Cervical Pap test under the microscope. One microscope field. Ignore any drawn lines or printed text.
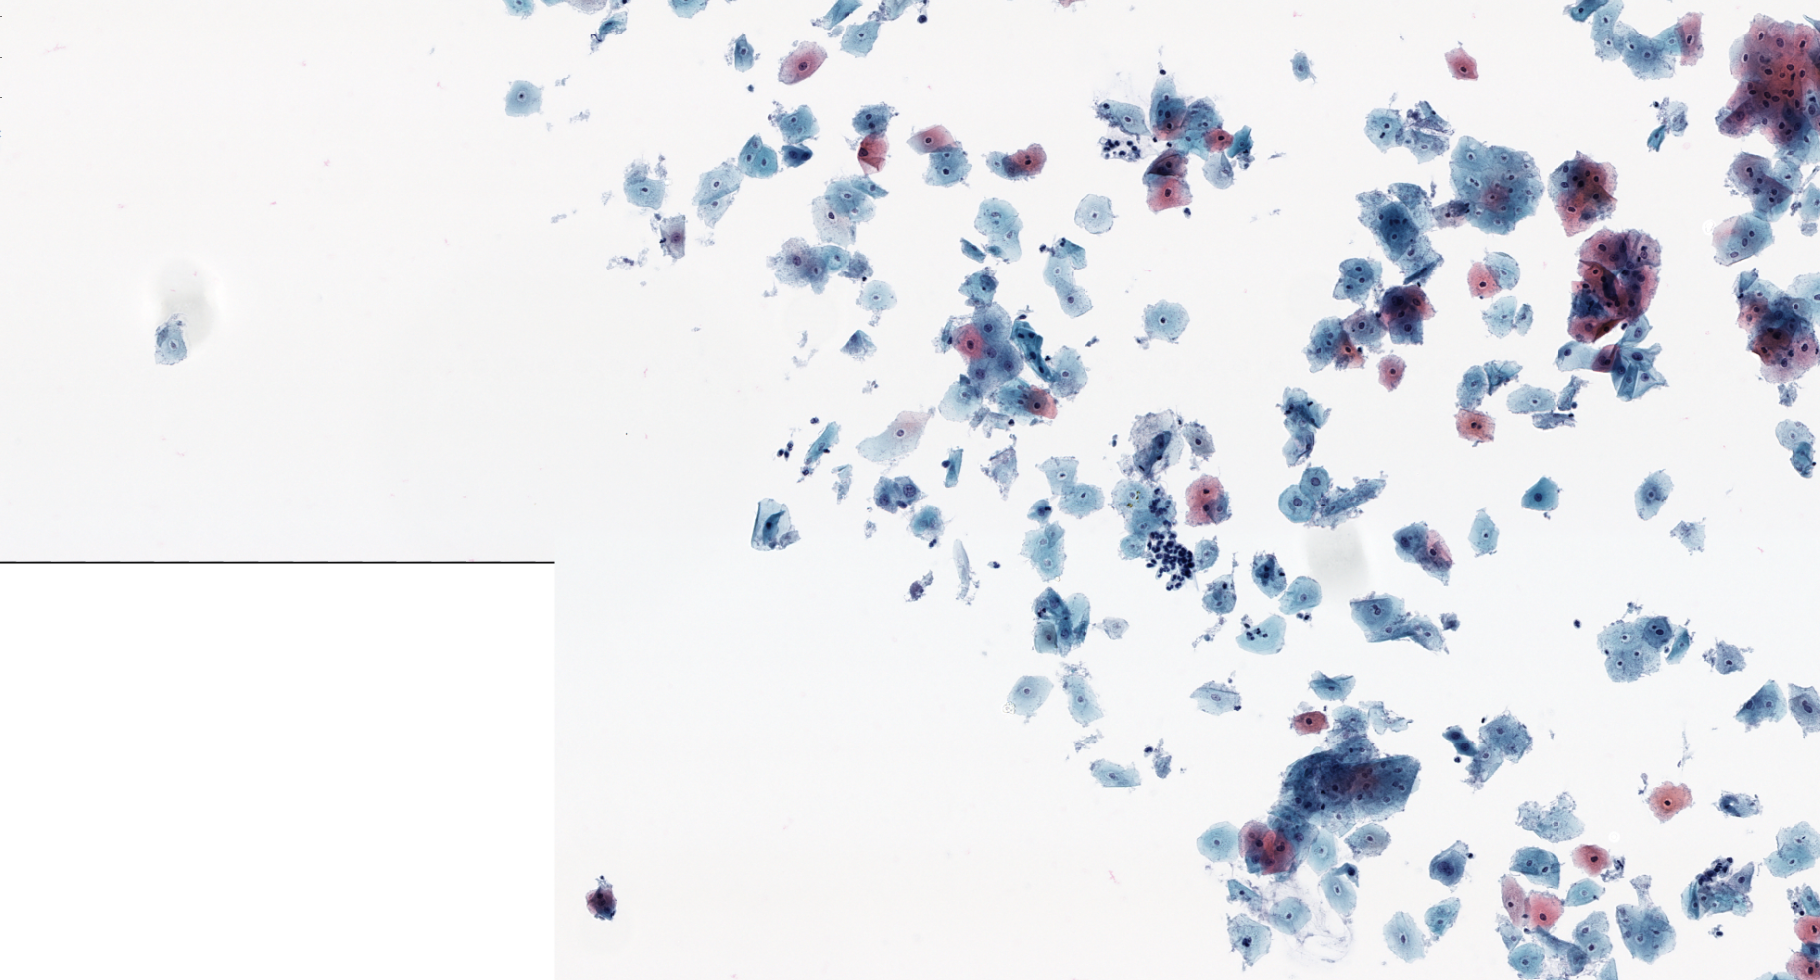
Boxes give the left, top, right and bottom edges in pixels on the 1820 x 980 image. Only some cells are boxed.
- left=981, top=654, right=1077, bottom=738: squamous cell(s) with a perinuclear halo
- left=1111, top=275, right=1221, bottom=366: squamous cell(s) with a perinuclear halo
- left=1416, top=109, right=1577, bottom=255: squamous cell(s) with a perinuclear halo
- left=1602, top=747, right=1722, bottom=855: squamous cell(s) with a perinuclear halo